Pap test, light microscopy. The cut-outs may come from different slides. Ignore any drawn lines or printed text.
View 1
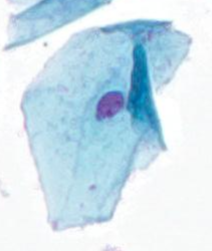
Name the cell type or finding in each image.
This shows superficial squamous cell(s).
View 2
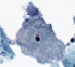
Seen here: Gardnerella vaginalis (shift in flora suggestive of bacterial vaginosis) (category: organism).
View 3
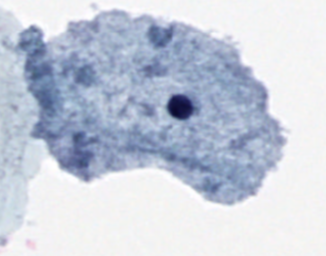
This shows Gardnerella vaginalis (shift in flora suggestive of bacterial vaginosis).